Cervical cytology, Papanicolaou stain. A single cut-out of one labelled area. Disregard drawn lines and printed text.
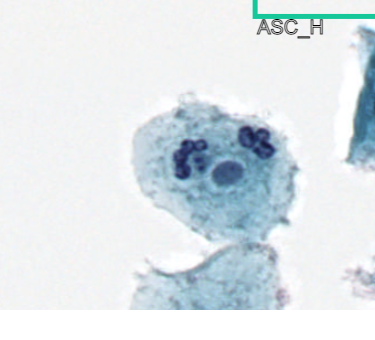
Interpretation: intermediate squamous cell(s).